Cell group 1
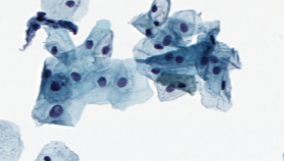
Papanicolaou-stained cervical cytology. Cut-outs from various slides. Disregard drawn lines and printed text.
Seen here: intermediate squamous cell(s) (category: normal cellular component).
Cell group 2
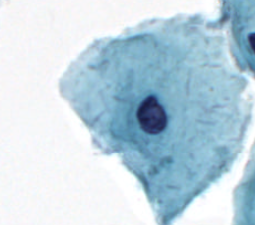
Seen here: intermediate squamous cell(s) (category: normal cellular component).